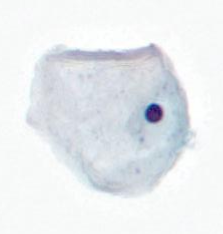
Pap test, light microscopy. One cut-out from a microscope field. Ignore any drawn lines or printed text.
Read as superficial squamous cell(s).